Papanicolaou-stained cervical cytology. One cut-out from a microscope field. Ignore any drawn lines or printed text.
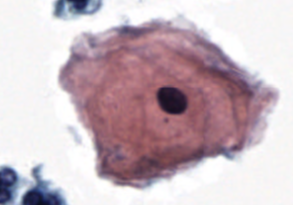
Superficial squamous cell(s). Category: normal cellular component.